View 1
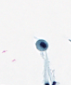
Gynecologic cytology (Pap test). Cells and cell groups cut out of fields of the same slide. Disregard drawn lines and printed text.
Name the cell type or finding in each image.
This shows parabasal cell(s).
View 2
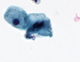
This shows squamous metaplasia.
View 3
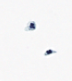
Polymorphonuclear neutrophil(s).
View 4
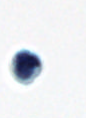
Interpretation: polymorphonuclear neutrophil(s).
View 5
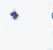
The finding here is polymorphonuclear neutrophil(s).
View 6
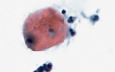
Read as keratotic change.